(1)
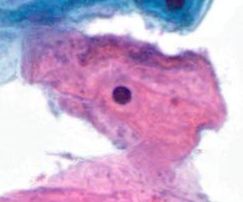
Pap test, light microscopy.
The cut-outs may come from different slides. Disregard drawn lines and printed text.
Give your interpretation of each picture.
Interpretation: shift in flora suggestive of bacterial vaginosis.
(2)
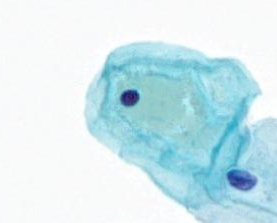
The finding here is superficial squamous cell(s).